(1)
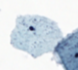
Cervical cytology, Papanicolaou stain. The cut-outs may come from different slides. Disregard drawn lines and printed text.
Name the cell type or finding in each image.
Interpretation: superficial squamous cell(s).
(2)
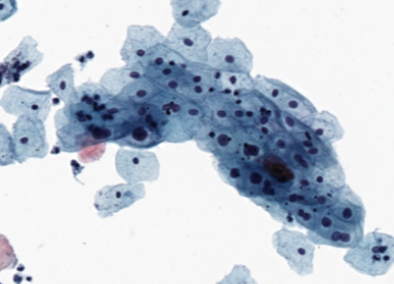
The finding here is atypical squamous cells of undetermined significance (ASC-US).
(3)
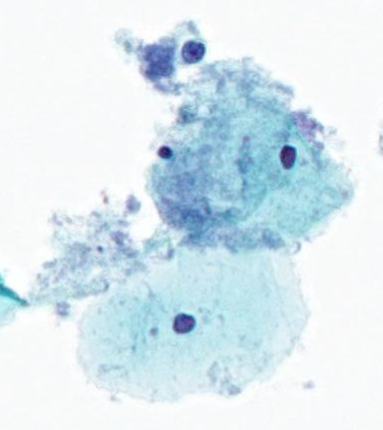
Superficial squamous cell(s).
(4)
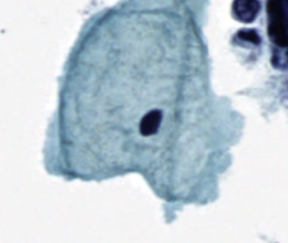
Read as superficial squamous cell(s).
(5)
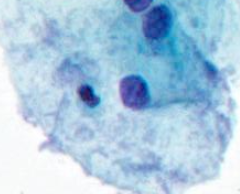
Read as shift in flora suggestive of bacterial vaginosis.
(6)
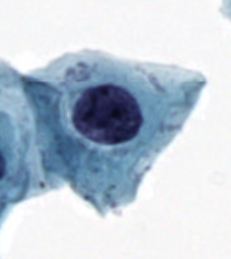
Low-grade squamous intraepithelial lesion (LSIL).